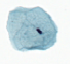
Gynecologic cytology (Pap test).
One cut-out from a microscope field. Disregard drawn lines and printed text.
This shows superficial squamous cell(s).